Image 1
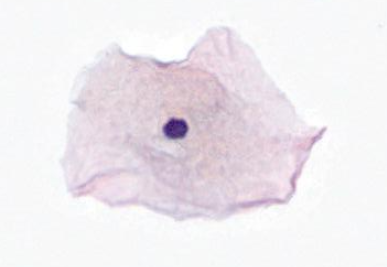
Papanicolaou-stained cervical cytology.
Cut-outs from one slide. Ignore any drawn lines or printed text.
Superficial squamous cell(s).
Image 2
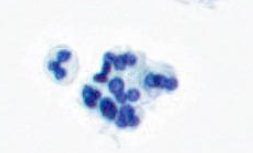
Polymorphonuclear neutrophil(s).
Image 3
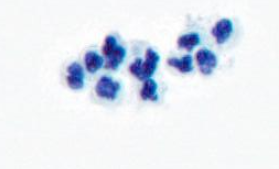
This shows polymorphonuclear neutrophil(s).
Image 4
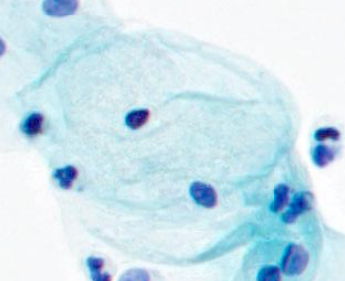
Superficial squamous cell(s).
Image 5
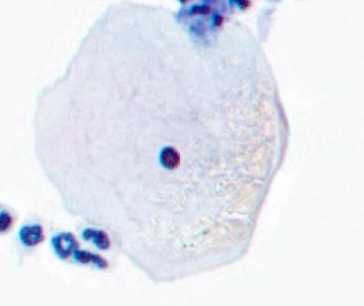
Superficial squamous cell(s). Category: normal cellular component.
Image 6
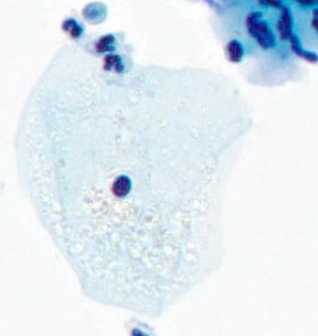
Seen here: superficial squamous cell(s) (category: normal cellular component).